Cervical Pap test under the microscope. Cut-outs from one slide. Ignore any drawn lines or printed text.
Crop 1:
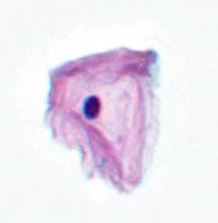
Superficial squamous cell(s). Category: normal cellular component.
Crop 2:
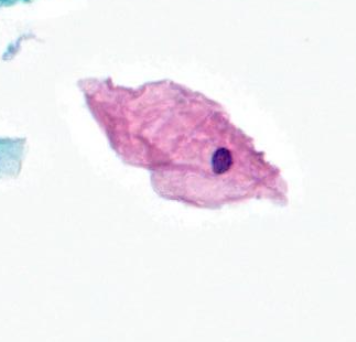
Seen here: superficial squamous cell(s) (category: normal cellular component).
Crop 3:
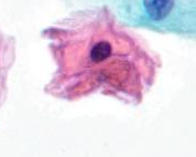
Seen here: superficial squamous cell(s) (category: normal cellular component).
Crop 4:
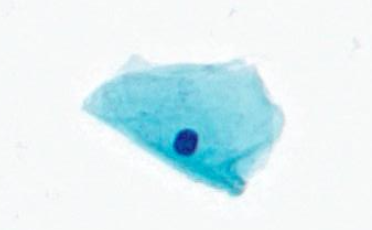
Intermediate squamous cell(s). Category: normal cellular component.
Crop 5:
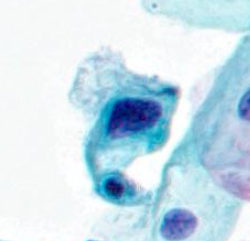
Seen here: LSIL (category: epithelial cell abnormality, squamous).